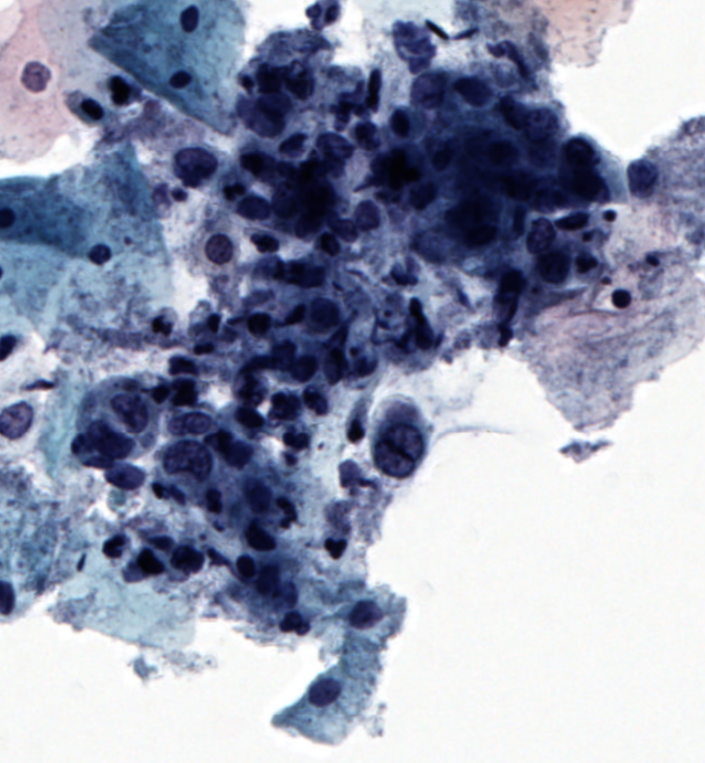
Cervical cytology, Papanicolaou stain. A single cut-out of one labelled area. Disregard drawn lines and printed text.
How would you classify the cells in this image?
Interpretation: HSIL.